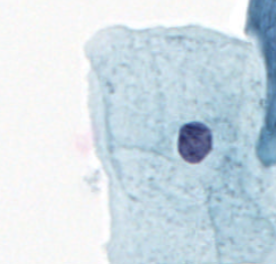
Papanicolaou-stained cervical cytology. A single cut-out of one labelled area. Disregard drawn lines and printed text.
Seen here: intermediate squamous cell(s) (category: normal cellular component).